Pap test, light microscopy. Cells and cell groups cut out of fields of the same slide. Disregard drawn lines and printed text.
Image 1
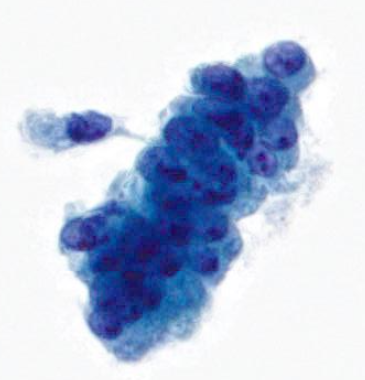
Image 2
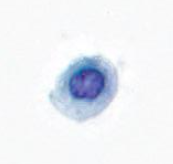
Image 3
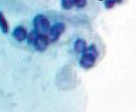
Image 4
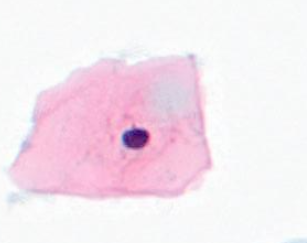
Image 1: endocervical glandular cell(s)
Image 2: squamous metaplasia
Image 3: polymorphonuclear neutrophil(s)
Image 4: superficial squamous cell(s)